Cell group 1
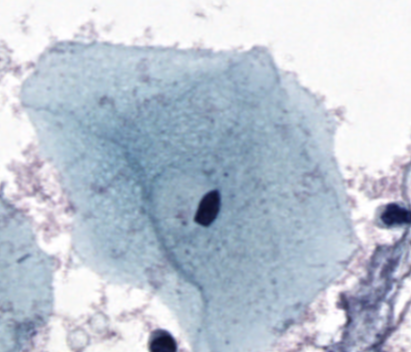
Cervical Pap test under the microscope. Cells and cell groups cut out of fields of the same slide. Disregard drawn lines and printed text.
Superficial squamous cell(s).
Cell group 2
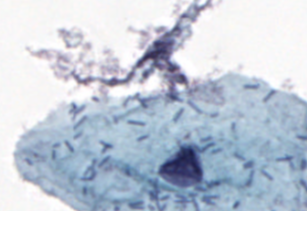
Interpretation: intermediate squamous cell(s).
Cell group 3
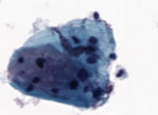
The finding here is intermediate squamous cell(s).
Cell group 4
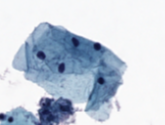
Seen here: intermediate squamous cell(s) (category: normal cellular component).
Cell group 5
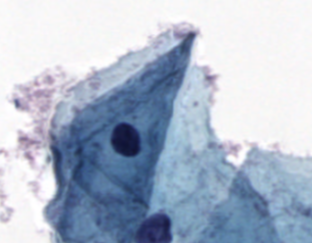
Interpretation: intermediate squamous cell(s).